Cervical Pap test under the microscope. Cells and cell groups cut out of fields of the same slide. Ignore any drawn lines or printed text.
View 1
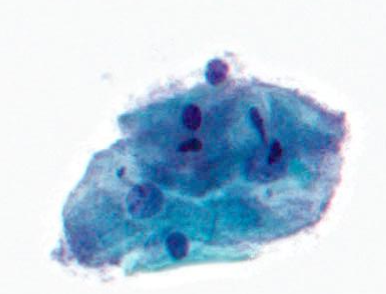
Finding: Gardnerella vaginalis
Category: organism
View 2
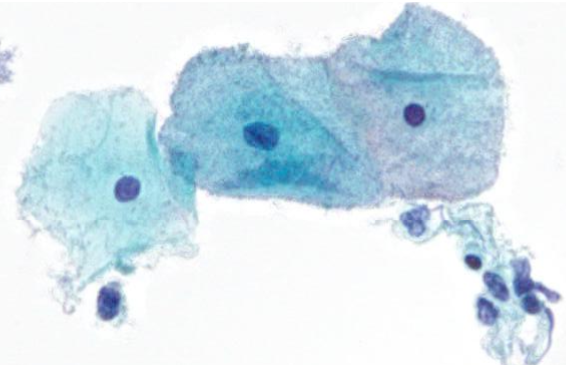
Finding: intermediate squamous cell(s)
Category: normal cellular component
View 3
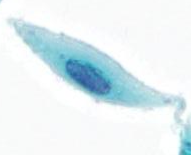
Finding: squamous metaplasia
Category: non-neoplastic finding
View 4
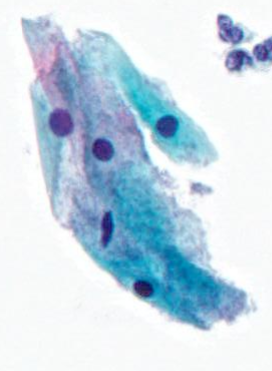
Finding: Gardnerella vaginalis
Category: organism
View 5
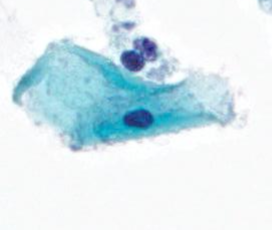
Finding: intermediate squamous cell(s)
Category: normal cellular component
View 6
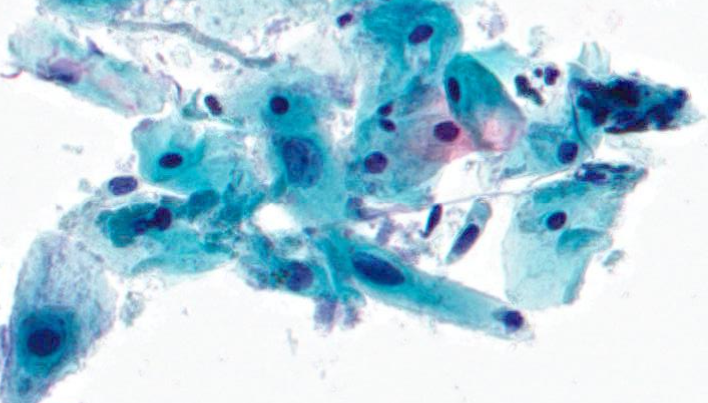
Finding: low-grade squamous intraepithelial lesion (LSIL)
Category: epithelial cell abnormality, squamous
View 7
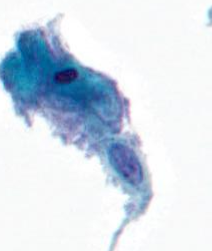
Finding: squamous metaplasia
Category: non-neoplastic finding
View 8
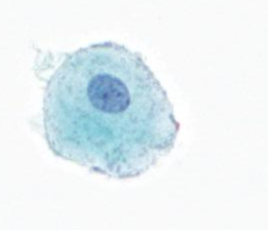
Finding: Gardnerella vaginalis
Category: organism